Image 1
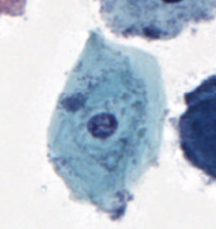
Pap test, light microscopy.
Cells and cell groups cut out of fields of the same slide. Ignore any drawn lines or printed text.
{"finding": "intermediate squamous cell(s)", "category": "normal cellular component"}
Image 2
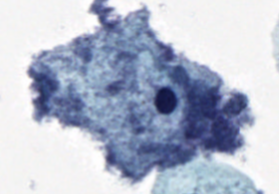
{"finding": "Gardnerella vaginalis", "category": "organism"}